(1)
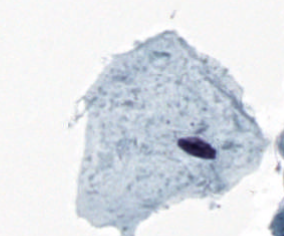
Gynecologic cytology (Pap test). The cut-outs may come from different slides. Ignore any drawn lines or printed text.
Read as intermediate squamous cell(s).
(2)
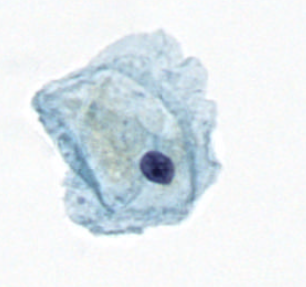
Interpretation: intermediate squamous cell(s).